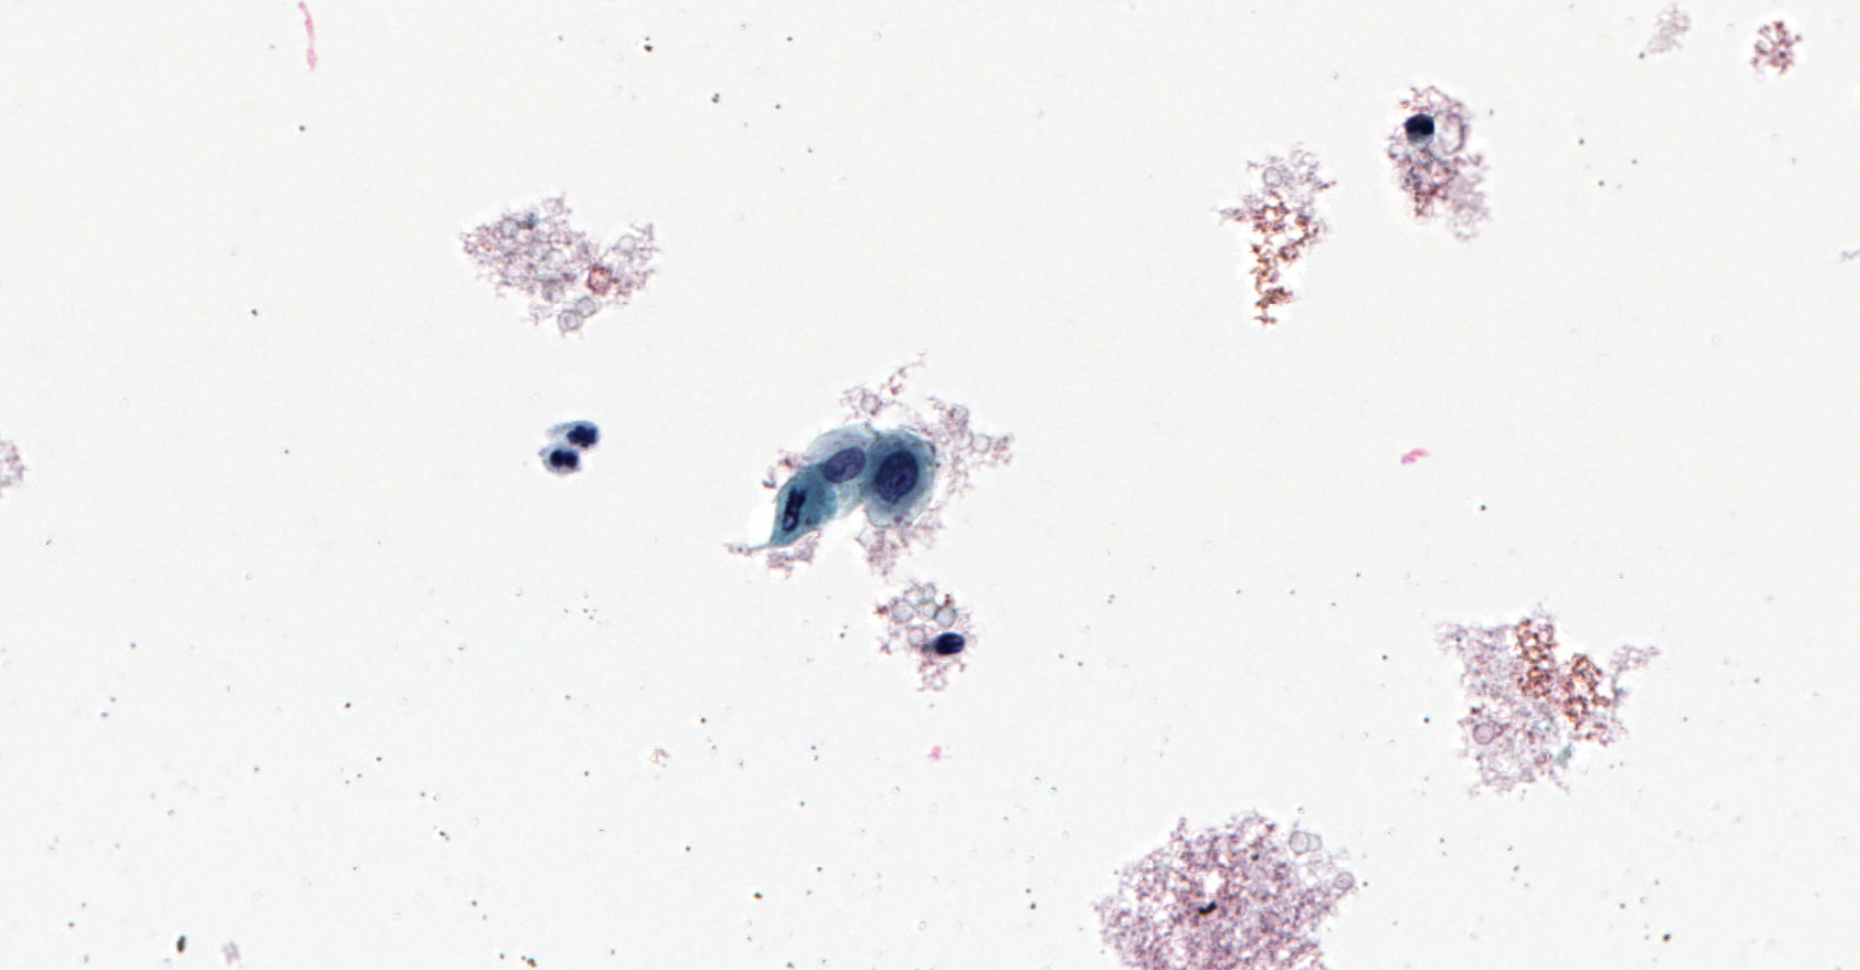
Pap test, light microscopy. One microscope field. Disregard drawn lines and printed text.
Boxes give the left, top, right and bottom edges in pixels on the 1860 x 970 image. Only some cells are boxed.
1. Polymorphonuclear neutrophil(s): left=475, top=359, right=663, bottom=543